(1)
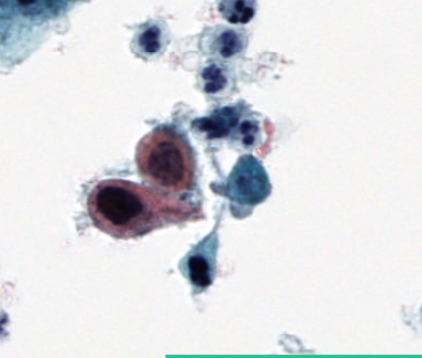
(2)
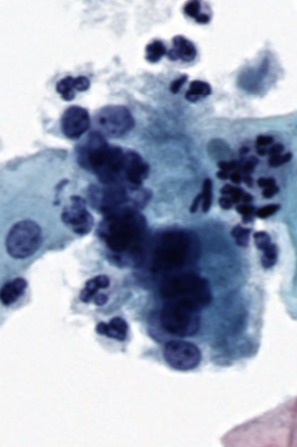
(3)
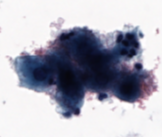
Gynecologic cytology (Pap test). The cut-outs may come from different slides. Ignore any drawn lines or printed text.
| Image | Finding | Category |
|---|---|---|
| 1 | high-grade squamous intraepithelial lesion (HSIL) | epithelial cell abnormality, squamous |
| 2 | endocervical glandular cell(s) | normal cellular component |
| 3 | cell(s) infected with herpes simplex virus (HSV) | organism |